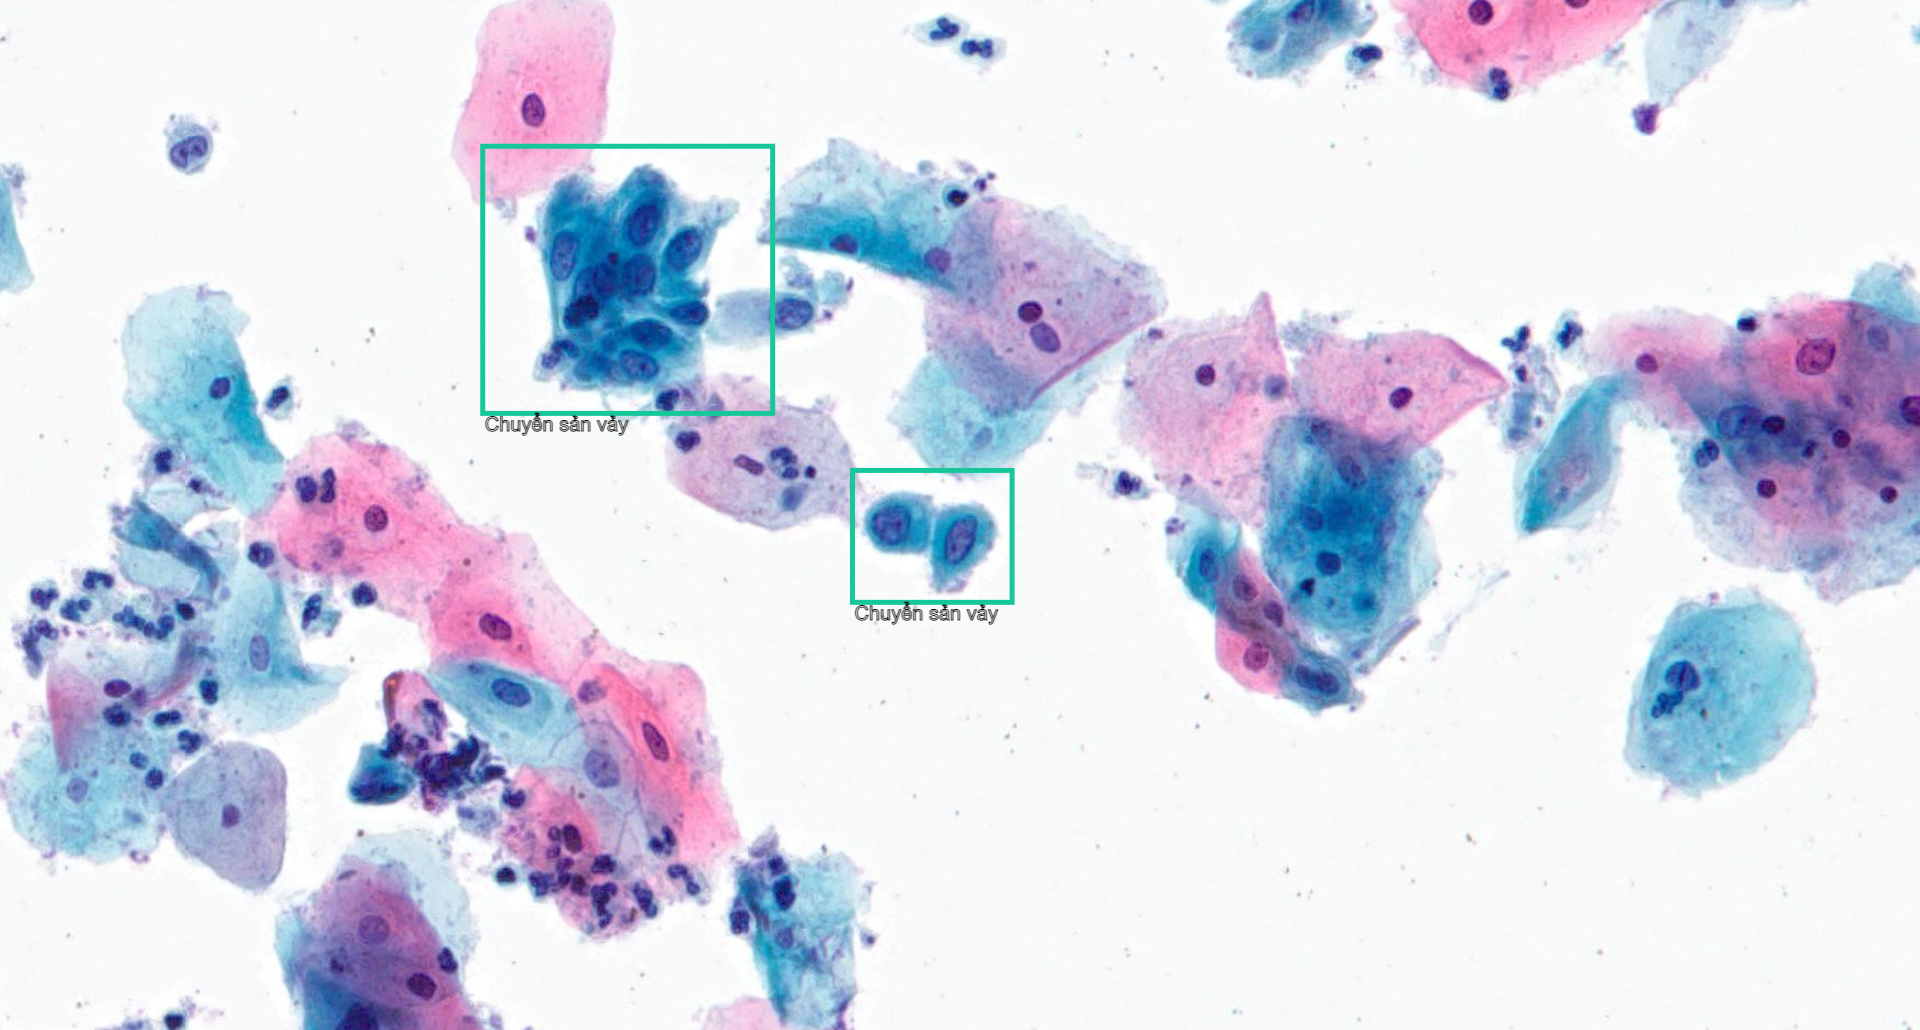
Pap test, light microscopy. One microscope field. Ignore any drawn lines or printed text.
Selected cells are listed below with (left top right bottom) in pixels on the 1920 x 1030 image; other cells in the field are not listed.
- (483 146 773 413): atypical squamous cells, cannot exclude HSIL (ASC-H)
- (852 470 1012 602): atypical squamous cells, cannot exclude HSIL (ASC-H)